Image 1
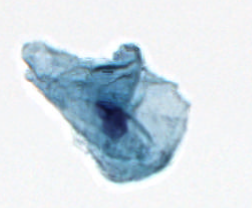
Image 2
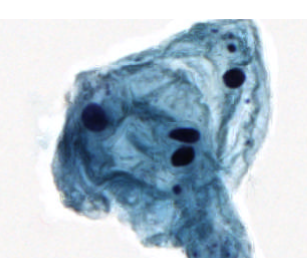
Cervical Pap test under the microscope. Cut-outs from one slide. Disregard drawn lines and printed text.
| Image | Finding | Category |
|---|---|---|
| 1 | intermediate squamous cell(s) | normal cellular component |
| 2 | intermediate squamous cell(s) | normal cellular component |